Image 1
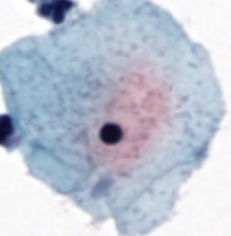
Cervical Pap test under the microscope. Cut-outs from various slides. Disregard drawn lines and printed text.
{"finding": "superficial squamous cell(s)", "category": "normal cellular component"}
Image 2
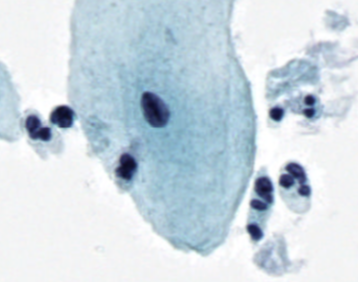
{"finding": "intermediate squamous cell(s)", "category": "normal cellular component"}
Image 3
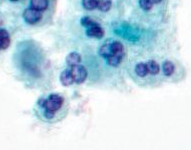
{"finding": "neutrophil(s)"}
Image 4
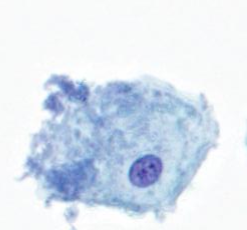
{"finding": "Gardnerella vaginalis", "category": "organism"}